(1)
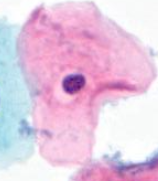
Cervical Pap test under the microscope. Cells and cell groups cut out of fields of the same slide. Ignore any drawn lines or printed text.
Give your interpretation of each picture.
Read as superficial squamous cell(s).
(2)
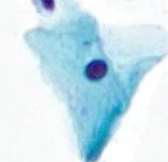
Superficial squamous cell(s).
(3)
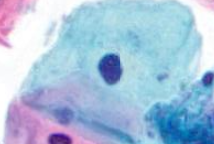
Read as superficial squamous cell(s).
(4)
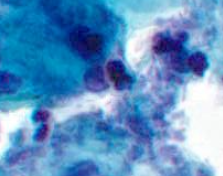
Read as Gardnerella vaginalis (shift in flora suggestive of bacterial vaginosis).
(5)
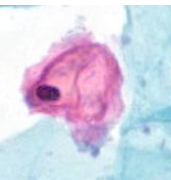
Seen here: superficial squamous cell(s) (category: normal cellular component).